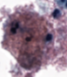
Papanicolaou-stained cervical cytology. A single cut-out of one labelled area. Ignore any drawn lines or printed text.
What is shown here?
Gardnerella vaginalis (shift in flora suggestive of bacterial vaginosis).